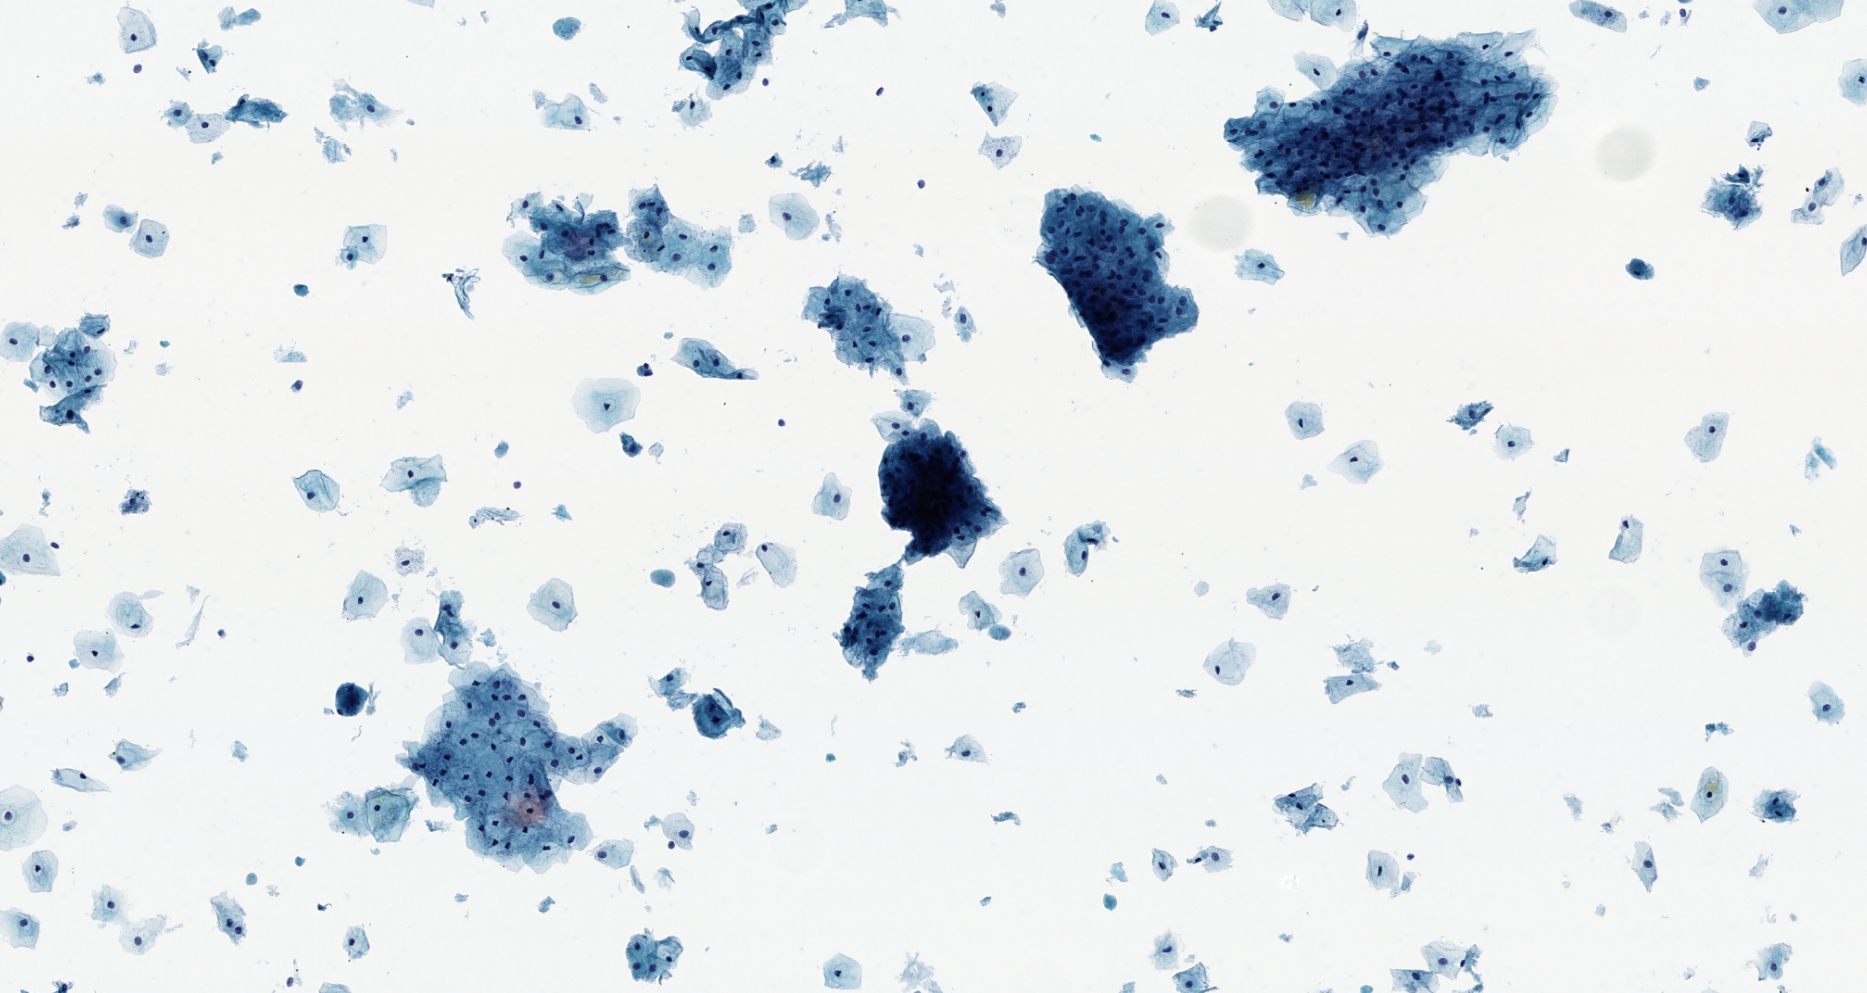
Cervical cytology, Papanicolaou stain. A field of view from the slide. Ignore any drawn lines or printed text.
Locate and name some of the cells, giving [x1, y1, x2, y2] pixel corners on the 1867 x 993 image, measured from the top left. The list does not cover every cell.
Intermediate squamous cell(s) at [801, 457, 869, 535]
Superficial squamous cell(s) at [1266, 389, 1412, 502]